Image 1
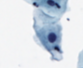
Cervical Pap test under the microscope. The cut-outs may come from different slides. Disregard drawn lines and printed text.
Intermediate squamous cell(s).
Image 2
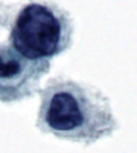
This shows ASC-H.
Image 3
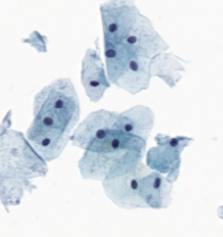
Read as intermediate squamous cell(s).
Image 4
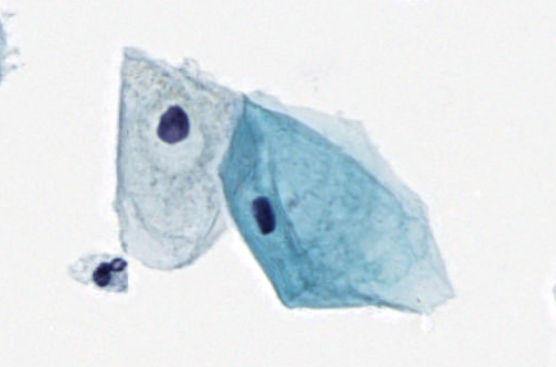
This shows intermediate squamous cell(s).
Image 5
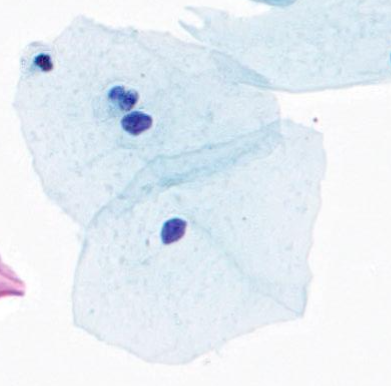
Superficial squamous cell(s). Category: normal cellular component.